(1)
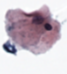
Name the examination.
Papanicolaou-stained cervical cytology.
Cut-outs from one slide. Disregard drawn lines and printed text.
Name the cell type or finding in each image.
The finding here is superficial squamous cell(s).
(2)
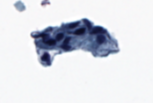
Atypical squamous cells of undetermined significance (ASC-US). Category: epithelial cell abnormality, squamous.
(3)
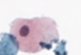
Read as keratotic change.
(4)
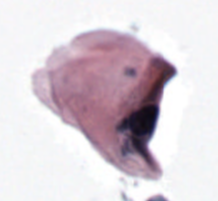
Interpretation: keratotic change.
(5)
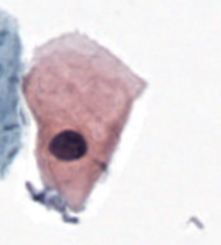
Keratotic change.